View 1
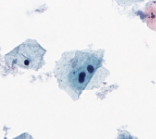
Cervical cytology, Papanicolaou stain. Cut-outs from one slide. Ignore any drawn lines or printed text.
Seen here: intermediate squamous cell(s) (category: normal cellular component).
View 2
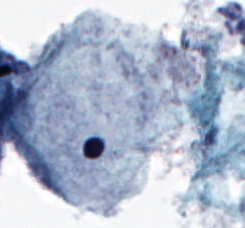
Gardnerella vaginalis. Category: organism.
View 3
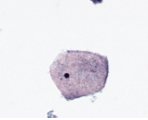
Gardnerella vaginalis.
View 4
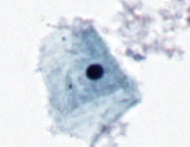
Interpretation: superficial squamous cell(s).
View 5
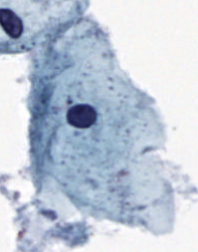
Intermediate squamous cell(s).
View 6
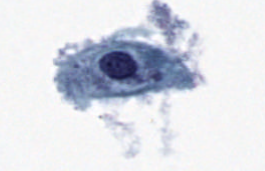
This shows Gardnerella vaginalis.